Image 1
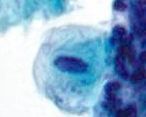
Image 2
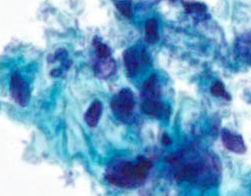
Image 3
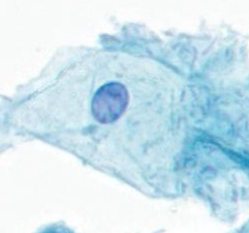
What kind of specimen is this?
Cervical Pap test under the microscope.
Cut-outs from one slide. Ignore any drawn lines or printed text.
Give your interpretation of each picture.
Image 1: ASC-US
Image 2: cell(s) infected with herpes simplex virus (HSV)
Image 3: ASC-US